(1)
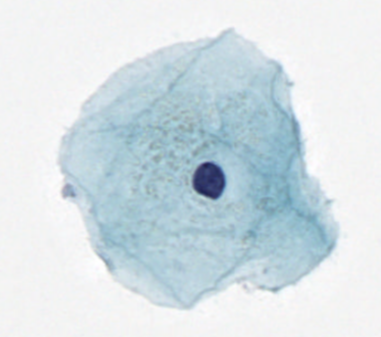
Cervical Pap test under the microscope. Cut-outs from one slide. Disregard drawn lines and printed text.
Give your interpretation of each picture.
Intermediate squamous cell(s). Category: normal cellular component.
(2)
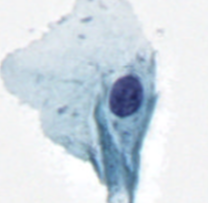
This shows intermediate squamous cell(s).
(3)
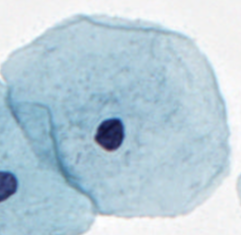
This shows intermediate squamous cell(s).
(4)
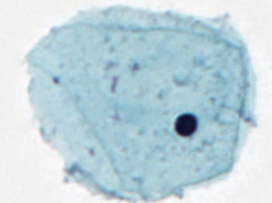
Superficial squamous cell(s). Category: normal cellular component.
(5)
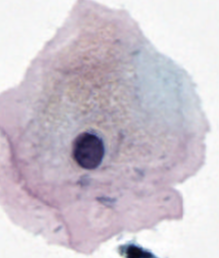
Intermediate squamous cell(s). Category: normal cellular component.